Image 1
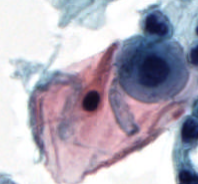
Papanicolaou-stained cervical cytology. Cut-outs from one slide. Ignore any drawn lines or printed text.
Seen here: superficial squamous cell(s) (category: normal cellular component).
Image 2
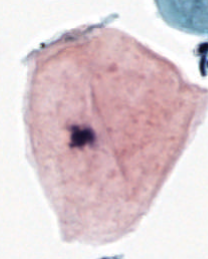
Seen here: superficial squamous cell(s) (category: normal cellular component).
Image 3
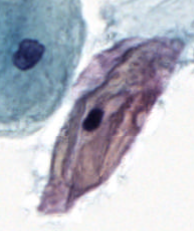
Seen here: superficial squamous cell(s) (category: normal cellular component).
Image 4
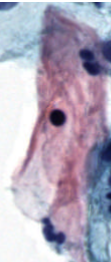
This shows superficial squamous cell(s).
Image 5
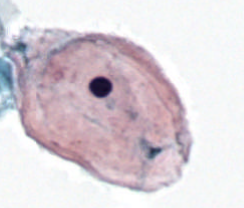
Superficial squamous cell(s). Category: normal cellular component.